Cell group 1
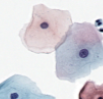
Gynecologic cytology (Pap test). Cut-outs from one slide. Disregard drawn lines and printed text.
Read as superficial squamous cell(s).
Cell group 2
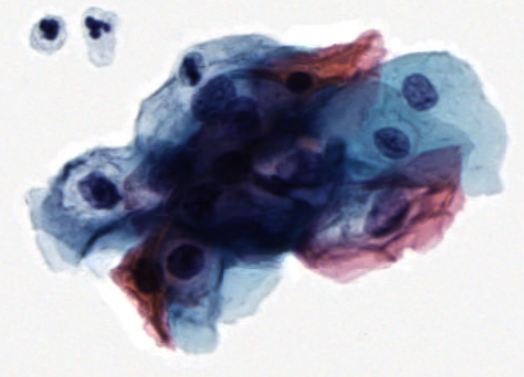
Low-grade squamous intraepithelial lesion (LSIL). Category: epithelial cell abnormality, squamous.
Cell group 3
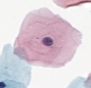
Interpretation: superficial squamous cell(s).
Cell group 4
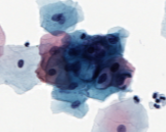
Read as ASC-US.
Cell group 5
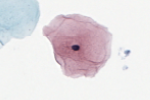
Interpretation: superficial squamous cell(s).
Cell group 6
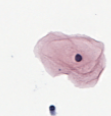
Superficial squamous cell(s). Category: normal cellular component.